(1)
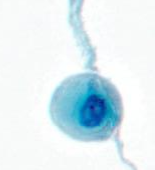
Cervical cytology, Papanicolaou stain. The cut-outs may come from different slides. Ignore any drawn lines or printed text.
Finding: squamous metaplasia
Category: non-neoplastic finding
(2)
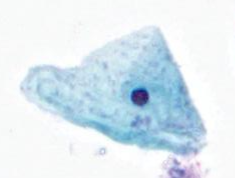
Finding: superficial squamous cell(s)
Category: normal cellular component
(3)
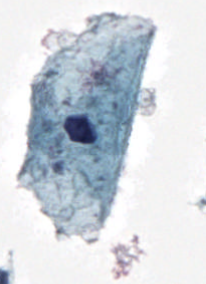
Finding: superficial squamous cell(s)
Category: normal cellular component
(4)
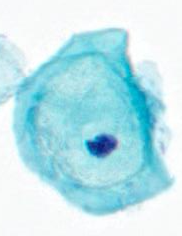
Finding: superficial squamous cell(s)
Category: normal cellular component
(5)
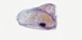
Finding: superficial squamous cell(s)
Category: normal cellular component
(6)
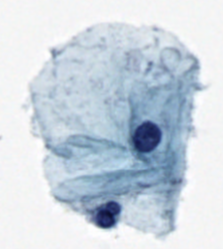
Finding: intermediate squamous cell(s)
Category: normal cellular component
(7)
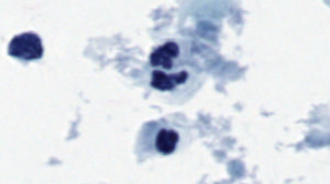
Finding: neutrophil(s)
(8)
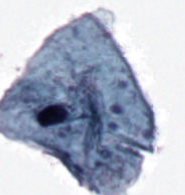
Finding: intermediate squamous cell(s)
Category: normal cellular component